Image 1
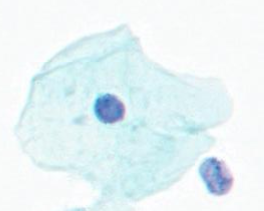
Papanicolaou-stained cervical cytology.
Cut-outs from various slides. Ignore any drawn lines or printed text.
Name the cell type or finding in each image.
Interpretation: intermediate squamous cell(s).
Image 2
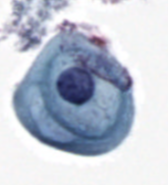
Interpretation: low-grade squamous intraepithelial lesion (LSIL).
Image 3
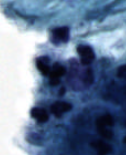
Interpretation: neutrophil(s).
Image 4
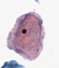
Seen here: superficial squamous cell(s) (category: normal cellular component).